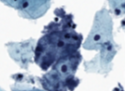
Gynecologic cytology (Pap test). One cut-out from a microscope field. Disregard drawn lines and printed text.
Finding: Gardnerella vaginalis (shift in flora suggestive of bacterial vaginosis)
Category: organism